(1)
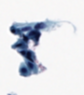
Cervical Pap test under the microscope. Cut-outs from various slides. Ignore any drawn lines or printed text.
Squamous metaplasia. Category: non-neoplastic finding.
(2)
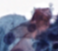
Keratotic change. Category: non-neoplastic finding.
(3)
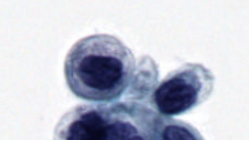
This shows atypical squamous cells, cannot exclude HSIL (ASC-H).
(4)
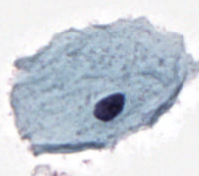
Superficial squamous cell(s).
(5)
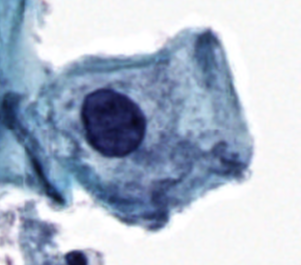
LSIL. Category: epithelial cell abnormality, squamous.